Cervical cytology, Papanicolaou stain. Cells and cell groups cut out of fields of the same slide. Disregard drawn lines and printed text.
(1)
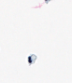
Interpretation: neutrophil(s).
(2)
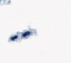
Read as neutrophil(s).